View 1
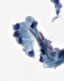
Gynecologic cytology (Pap test).
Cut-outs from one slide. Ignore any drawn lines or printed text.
{"finding": "endocervical cell(s)", "category": "normal cellular component"}
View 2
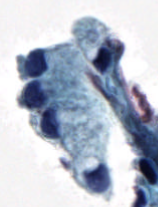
{"finding": "endocervical cell(s)", "category": "normal cellular component"}
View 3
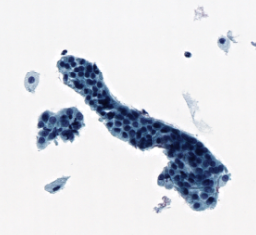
{"finding": "endocervical cell(s)", "category": "normal cellular component"}
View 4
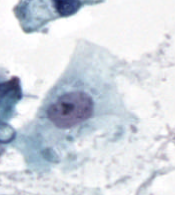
{"finding": "intermediate squamous cell(s)", "category": "normal cellular component"}